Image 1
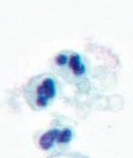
Gynecologic cytology (Pap test).
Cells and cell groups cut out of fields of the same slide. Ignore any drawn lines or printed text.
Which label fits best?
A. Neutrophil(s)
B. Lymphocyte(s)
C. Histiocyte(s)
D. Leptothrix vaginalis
A. Neutrophil(s)
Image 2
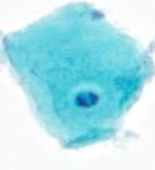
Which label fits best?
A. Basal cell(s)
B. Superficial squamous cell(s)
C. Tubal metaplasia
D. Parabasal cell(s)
B. Superficial squamous cell(s)
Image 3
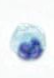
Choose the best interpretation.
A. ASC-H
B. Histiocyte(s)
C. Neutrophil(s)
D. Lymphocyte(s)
C. Neutrophil(s)